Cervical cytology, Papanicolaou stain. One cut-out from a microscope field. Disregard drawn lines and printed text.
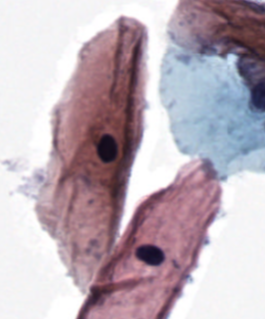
Interpretation: superficial squamous cell(s).